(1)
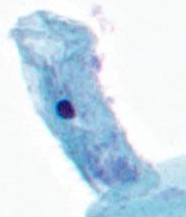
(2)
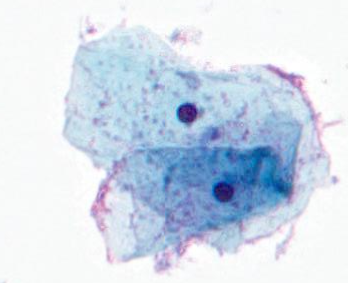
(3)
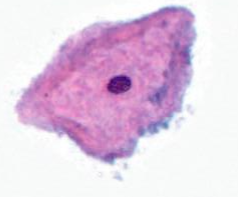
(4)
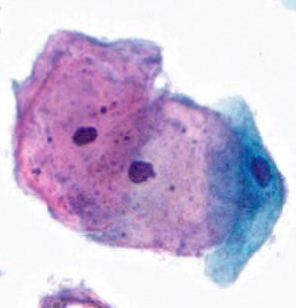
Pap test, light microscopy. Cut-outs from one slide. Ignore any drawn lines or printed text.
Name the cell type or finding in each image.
Image 1: Gardnerella vaginalis
Image 2: Gardnerella vaginalis
Image 3: superficial squamous cell(s)
Image 4: superficial squamous cell(s)